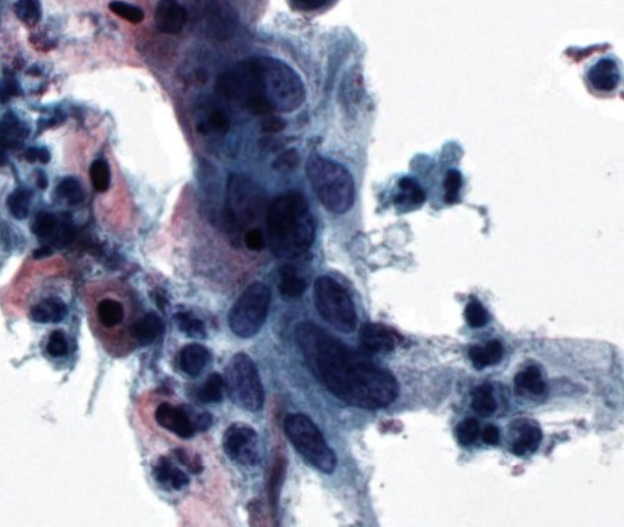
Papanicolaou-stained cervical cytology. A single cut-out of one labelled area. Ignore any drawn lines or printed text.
Finding: squamous cell carcinoma
Category: epithelial cell abnormality, squamous